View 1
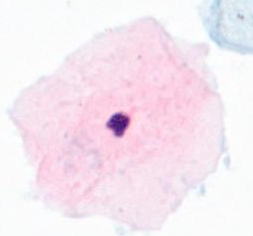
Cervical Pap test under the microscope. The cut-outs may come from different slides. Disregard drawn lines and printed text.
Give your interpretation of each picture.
Interpretation: superficial squamous cell(s).
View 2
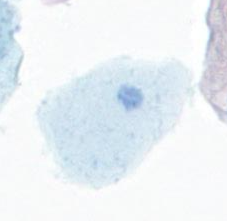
Seen here: superficial squamous cell(s) (category: normal cellular component).
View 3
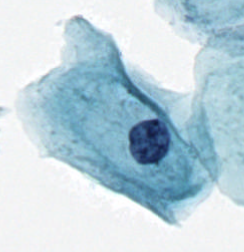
This shows intermediate squamous cell(s).
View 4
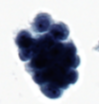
Endometrial cells.